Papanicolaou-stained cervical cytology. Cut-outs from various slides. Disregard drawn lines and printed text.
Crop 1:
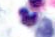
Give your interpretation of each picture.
This shows neutrophil(s).
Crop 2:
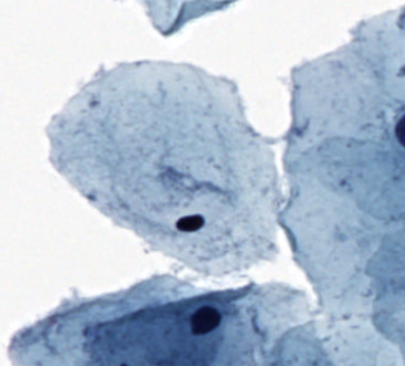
The finding here is superficial squamous cell(s).
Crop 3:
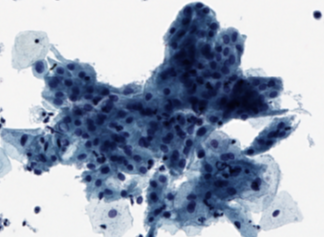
Interpretation: parabasal cell(s).
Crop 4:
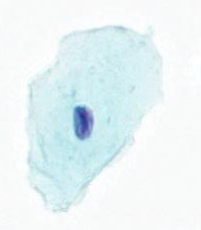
This shows intermediate squamous cell(s).
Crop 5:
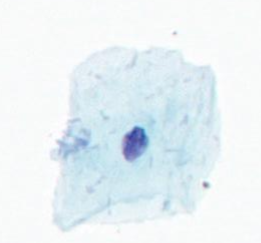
This shows intermediate squamous cell(s).